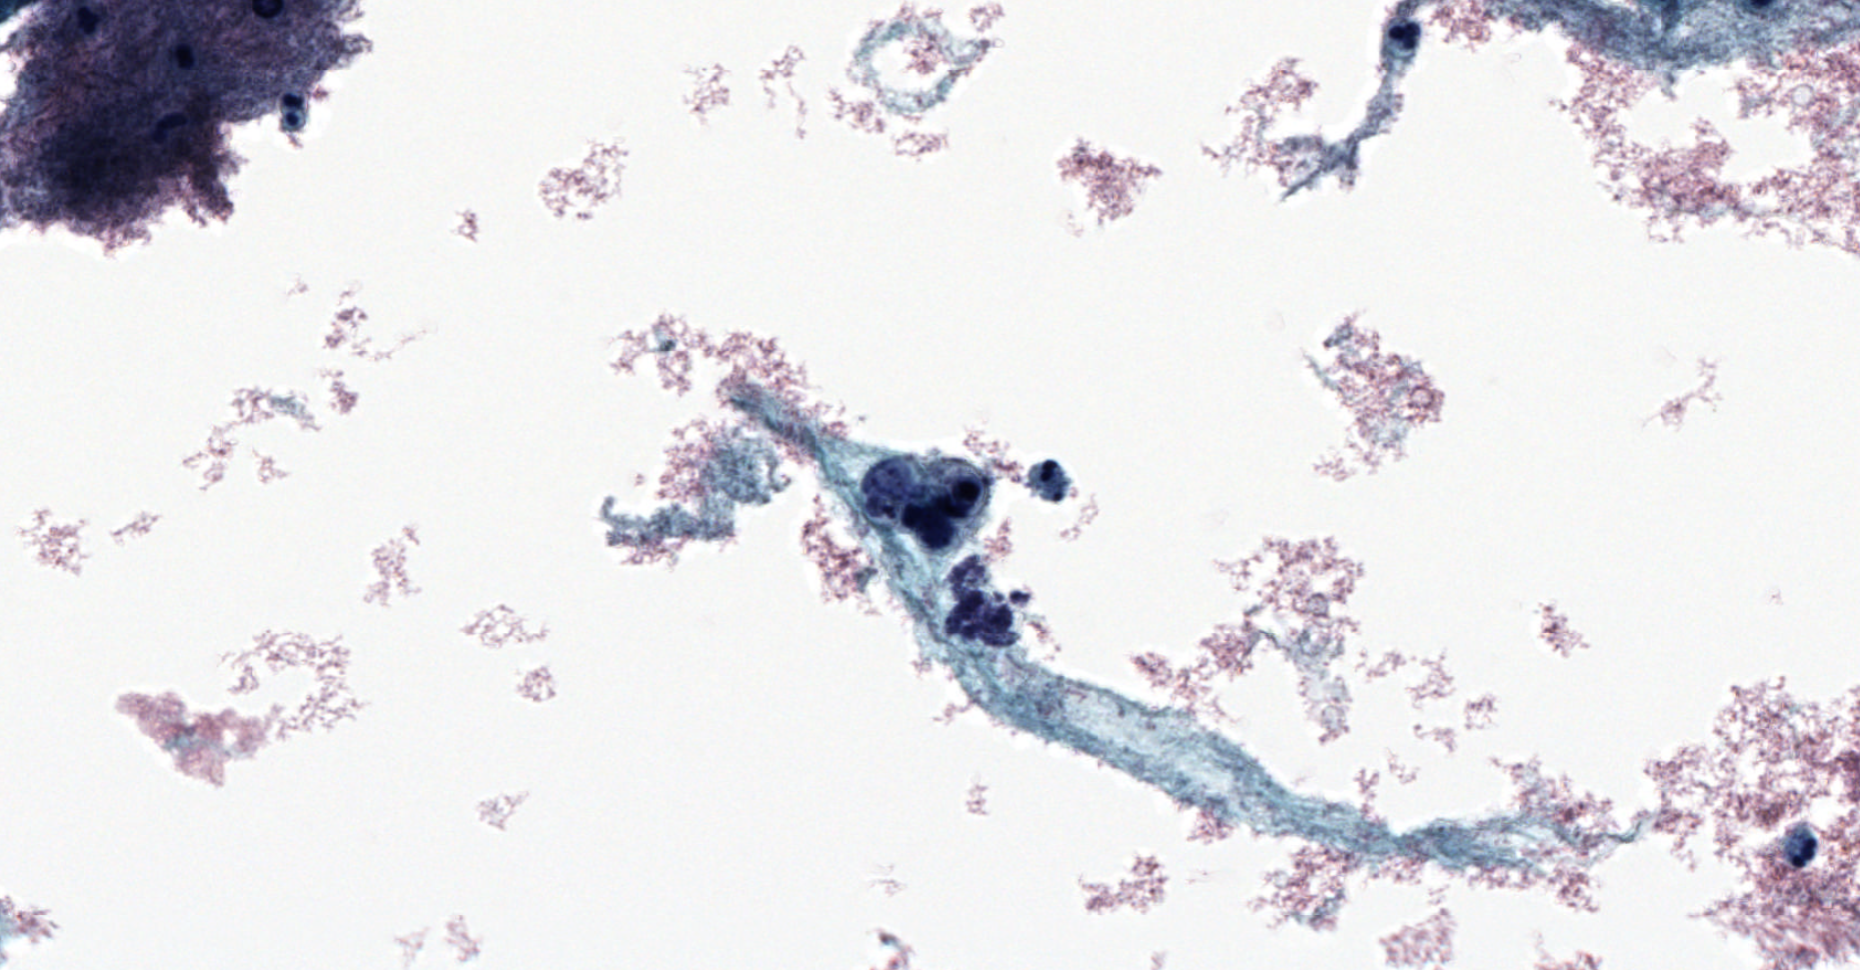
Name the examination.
Gynecologic cytology (Pap test).
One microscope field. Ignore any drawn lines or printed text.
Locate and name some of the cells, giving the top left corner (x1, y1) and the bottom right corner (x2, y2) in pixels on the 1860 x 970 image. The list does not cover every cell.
- x1=831, y1=412, x2=1075, y2=585: endocervical adenocarcinoma